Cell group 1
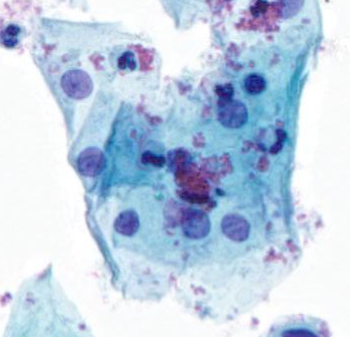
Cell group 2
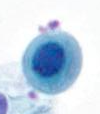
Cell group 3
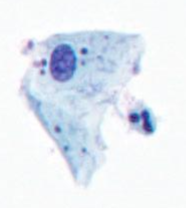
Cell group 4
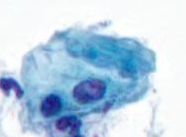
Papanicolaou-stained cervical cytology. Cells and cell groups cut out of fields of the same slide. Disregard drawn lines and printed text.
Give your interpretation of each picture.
Cell group 1: intermediate squamous cell(s)
Cell group 2: parabasal cell(s)
Cell group 3: intermediate squamous cell(s)
Cell group 4: intermediate squamous cell(s)